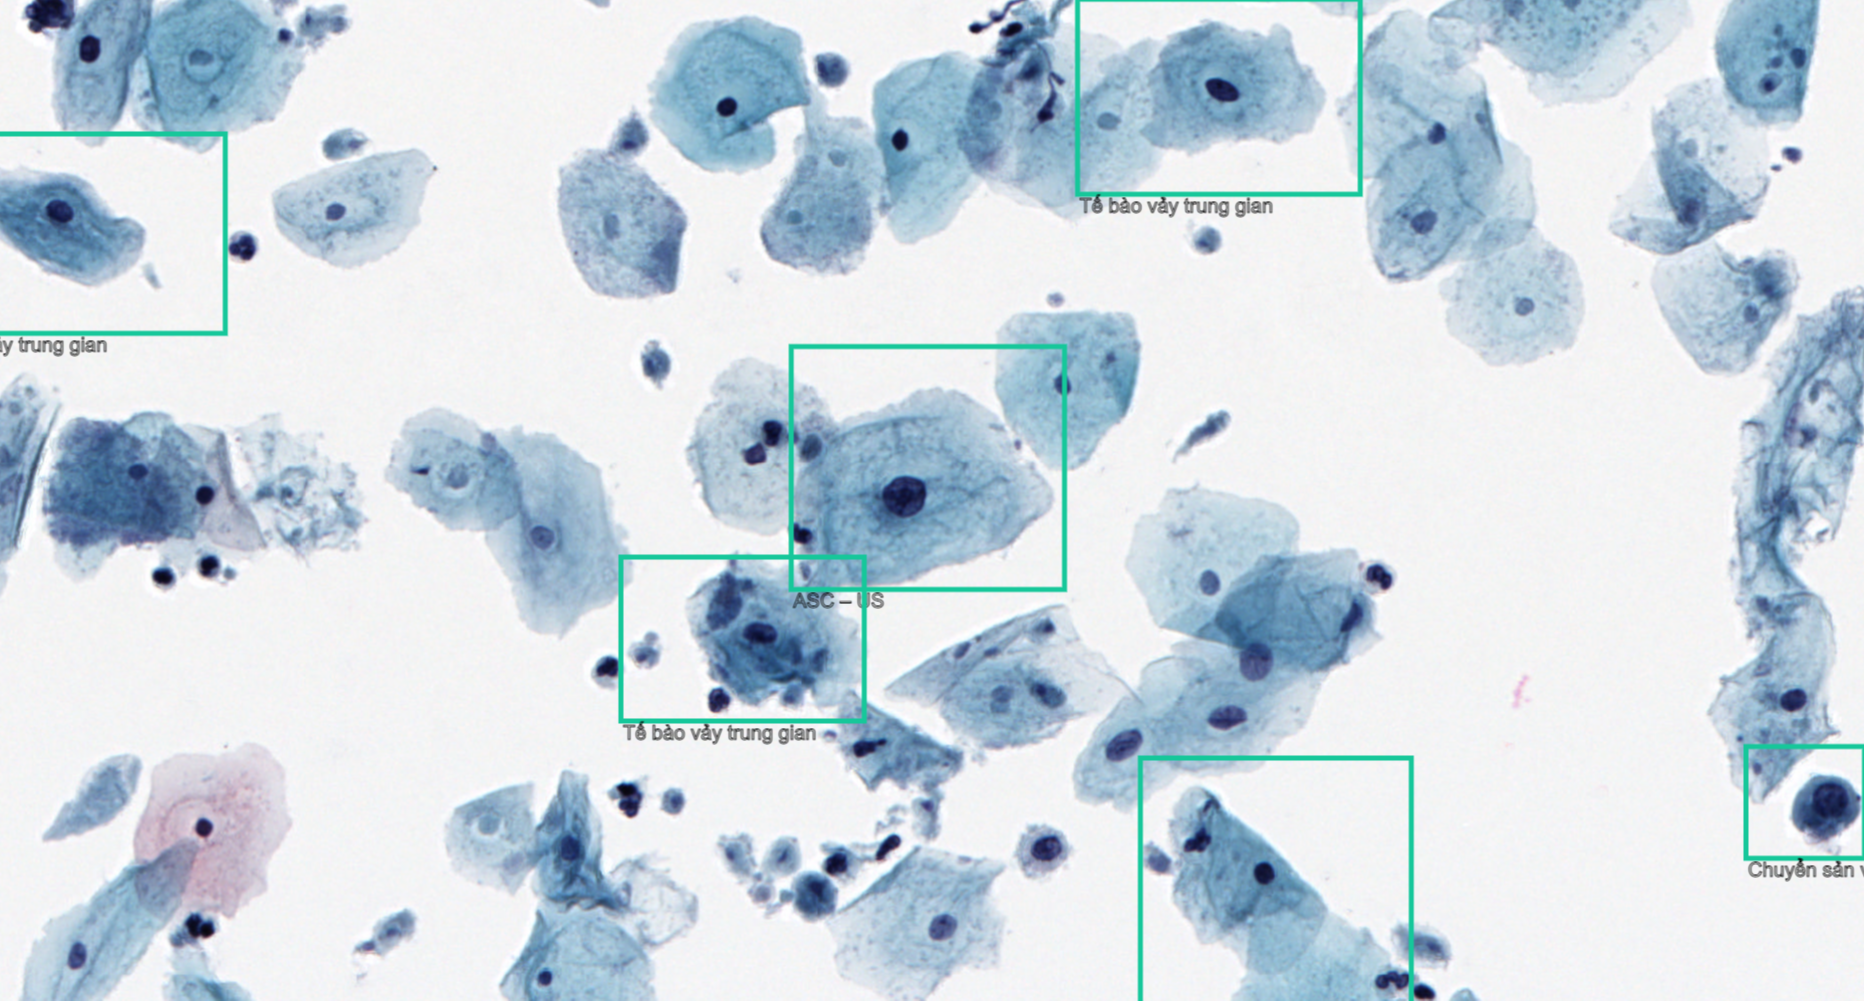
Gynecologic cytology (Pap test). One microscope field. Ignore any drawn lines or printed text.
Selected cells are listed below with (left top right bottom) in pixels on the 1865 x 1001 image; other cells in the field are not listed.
- (621 558 865 722): intermediate squamous cell(s)
- (792 347 1065 590): atypical squamous cells of undetermined significance (ASC-US)
- (1078 0 1361 195): intermediate squamous cell(s)
- (1119 478 1326 666): intermediate squamous cell(s)
- (1141 759 1412 1001): intermediate squamous cell(s)
- (1374 95 1568 302): intermediate squamous cell(s)
- (1746 747 1865 859): squamous metaplasia